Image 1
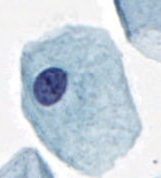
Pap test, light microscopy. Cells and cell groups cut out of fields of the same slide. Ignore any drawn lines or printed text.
Interpretation: intermediate squamous cell(s).
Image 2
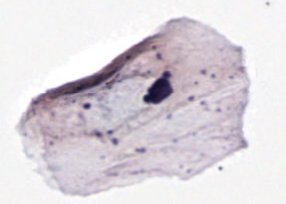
Superficial squamous cell(s). Category: normal cellular component.
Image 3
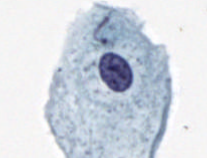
Seen here: intermediate squamous cell(s) (category: normal cellular component).
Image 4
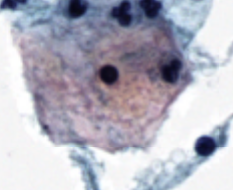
The finding here is superficial squamous cell(s).
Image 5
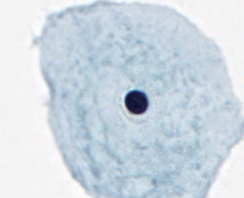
The finding here is superficial squamous cell(s).
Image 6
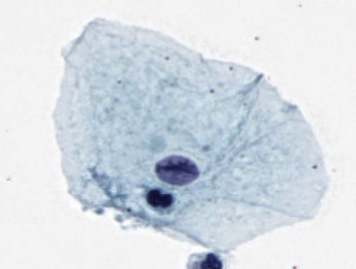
This shows intermediate squamous cell(s).
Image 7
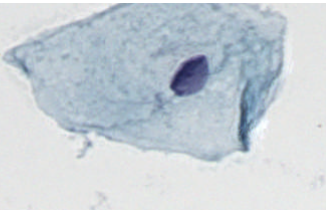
Seen here: intermediate squamous cell(s) (category: normal cellular component).
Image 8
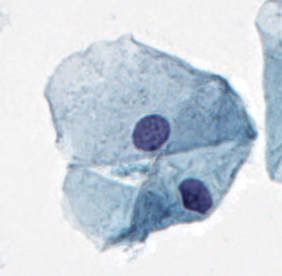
Seen here: intermediate squamous cell(s) (category: normal cellular component).